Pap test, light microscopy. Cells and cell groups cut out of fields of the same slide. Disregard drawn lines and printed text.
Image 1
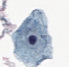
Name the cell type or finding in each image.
The finding here is intermediate squamous cell(s).
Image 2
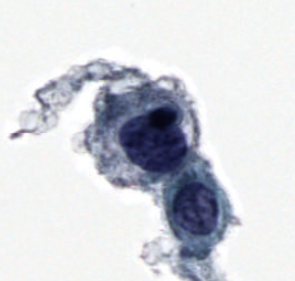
Atypical squamous cells, cannot exclude HSIL (ASC-H).
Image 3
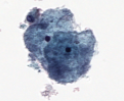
This shows shift in flora suggestive of bacterial vaginosis.